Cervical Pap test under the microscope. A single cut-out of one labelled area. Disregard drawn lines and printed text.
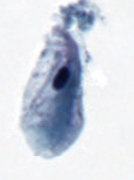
Read as superficial squamous cell(s).